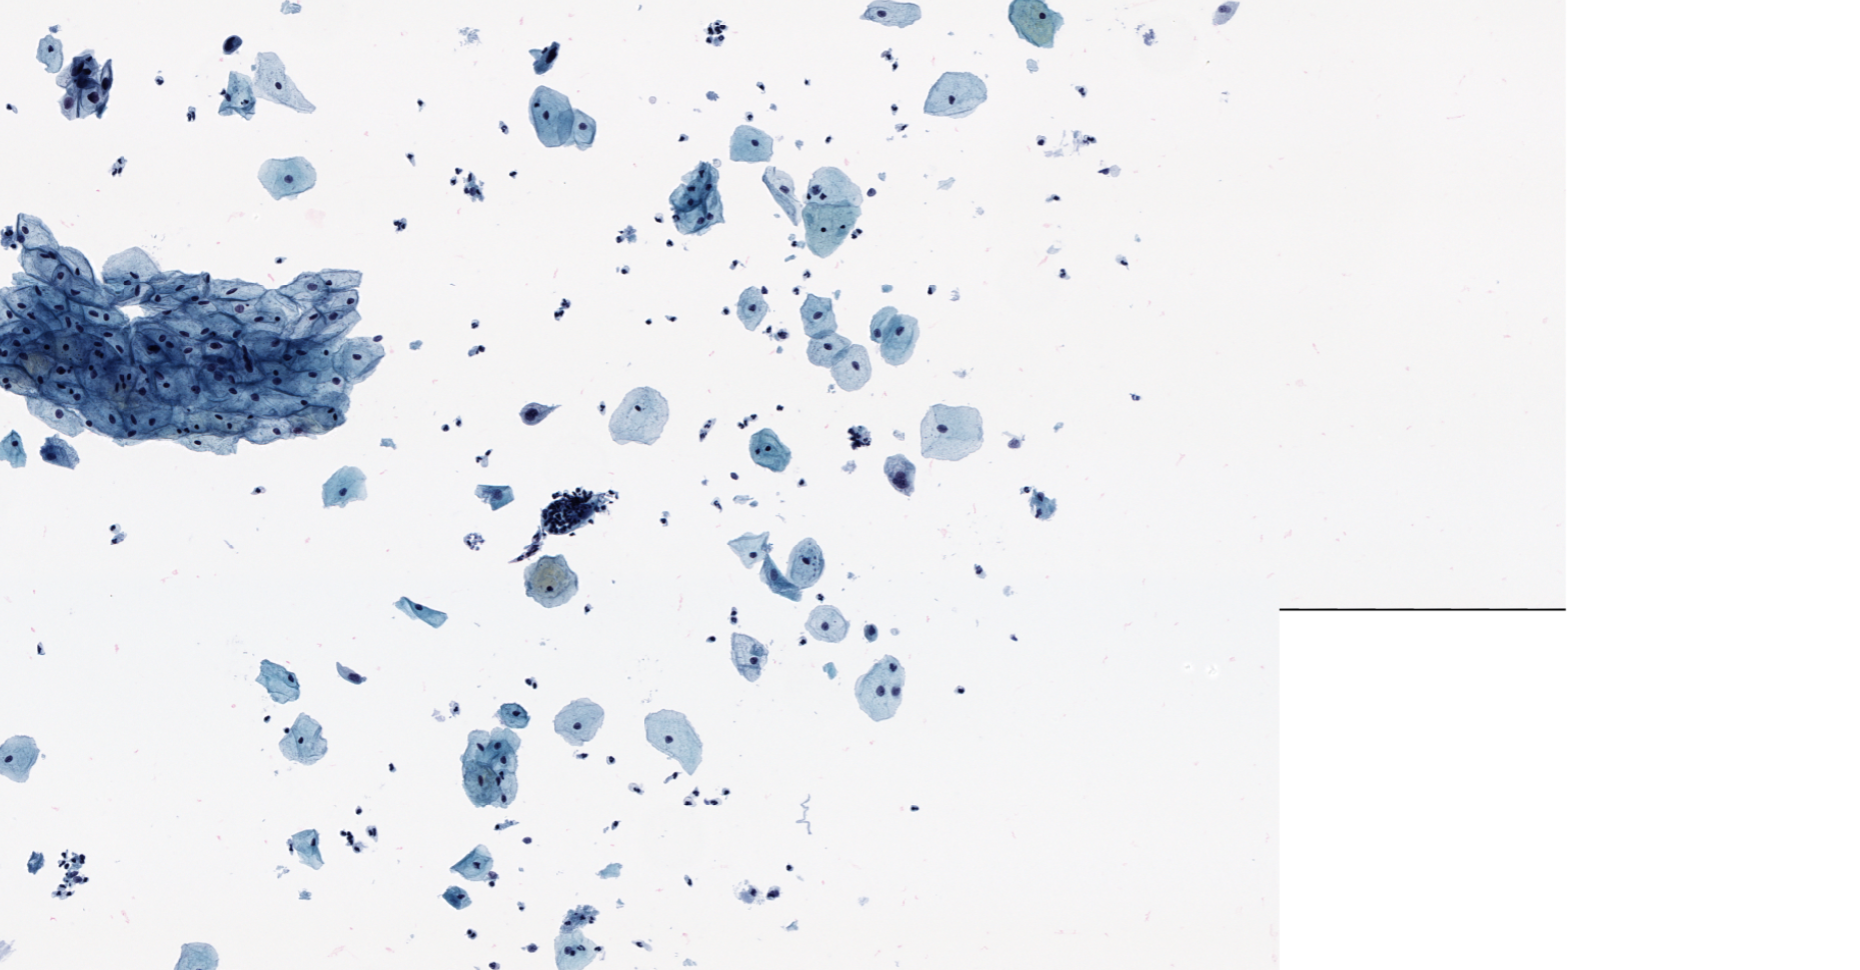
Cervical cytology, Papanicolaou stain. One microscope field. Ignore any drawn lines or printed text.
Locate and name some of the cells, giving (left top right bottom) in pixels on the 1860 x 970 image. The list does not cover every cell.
- (804 425 983 536): atypical squamous cells of undetermined significance (ASC-US)